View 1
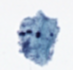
Cervical Pap test under the microscope.
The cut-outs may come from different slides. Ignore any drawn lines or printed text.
The finding here is shift in flora suggestive of bacterial vaginosis.
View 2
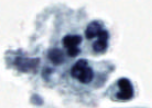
The finding here is neutrophil(s).
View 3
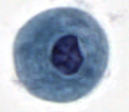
Interpretation: parabasal cell(s).
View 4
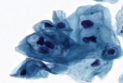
Read as low-grade squamous intraepithelial lesion (LSIL).
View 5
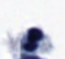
Read as neutrophil(s).
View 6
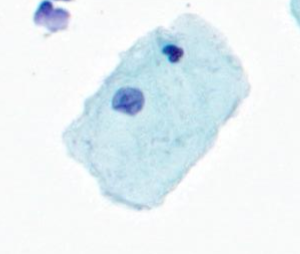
Interpretation: intermediate squamous cell(s).
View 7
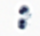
Neutrophil(s).
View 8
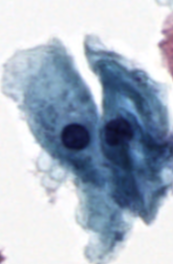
The finding here is atypical squamous cells of undetermined significance (ASC-US).